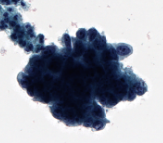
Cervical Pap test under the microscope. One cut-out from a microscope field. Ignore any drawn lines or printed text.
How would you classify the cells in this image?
Seen here: high-grade squamous intraepithelial lesion (HSIL) (category: epithelial cell abnormality, squamous).